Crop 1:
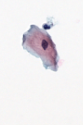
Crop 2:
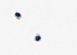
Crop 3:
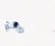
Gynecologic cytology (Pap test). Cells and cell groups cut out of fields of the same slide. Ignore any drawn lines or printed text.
{"crop_1": "keratotic change", "crop_2": "neutrophil(s)", "crop_3": "neutrophil(s)"}